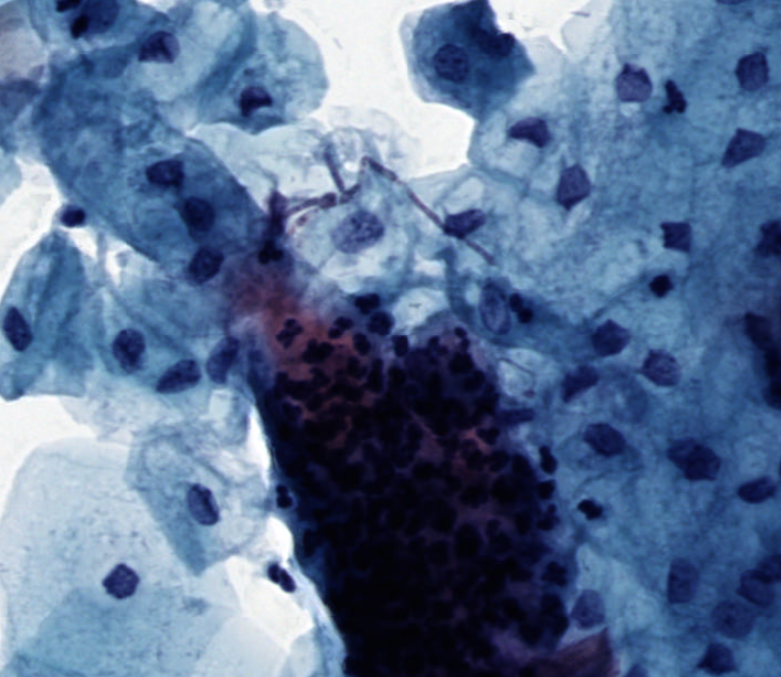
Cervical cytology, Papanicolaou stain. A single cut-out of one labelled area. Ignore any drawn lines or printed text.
Read as fungal organisms morphologically consistent with Candida spp.